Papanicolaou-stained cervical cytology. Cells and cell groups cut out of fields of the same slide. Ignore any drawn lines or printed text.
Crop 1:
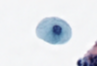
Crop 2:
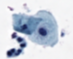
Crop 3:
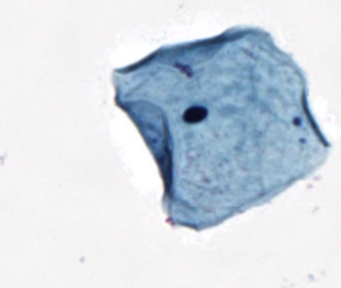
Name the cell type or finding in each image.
Crop 1: squamous metaplasia
Crop 2: squamous metaplasia
Crop 3: superficial squamous cell(s)